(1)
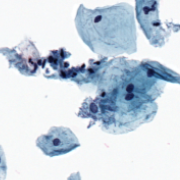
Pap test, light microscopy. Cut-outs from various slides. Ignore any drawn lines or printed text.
The finding here is polymorphonuclear neutrophil(s).
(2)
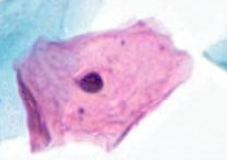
Interpretation: superficial squamous cell(s).
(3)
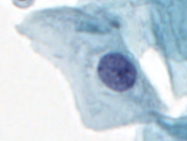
Read as intermediate squamous cell(s).
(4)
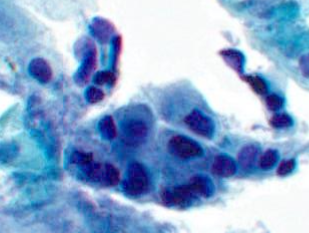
Interpretation: endocervical glandular cell(s).
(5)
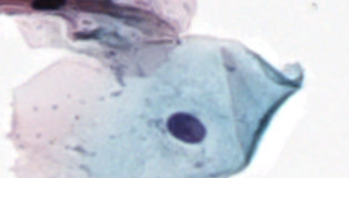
The finding here is superficial squamous cell(s).